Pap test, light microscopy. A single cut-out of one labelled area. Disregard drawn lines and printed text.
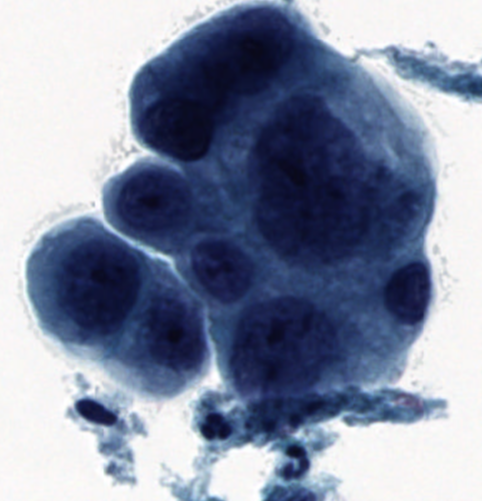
{"finding": "adenocarcinoma in situ", "category": "epithelial cell abnormality, glandular"}